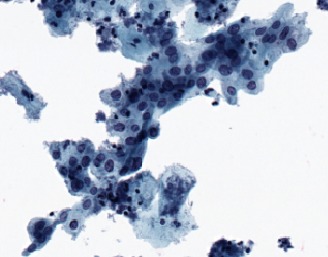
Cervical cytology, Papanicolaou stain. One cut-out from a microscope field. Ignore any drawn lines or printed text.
Seen here: parabasal cell(s) (category: normal cellular component).